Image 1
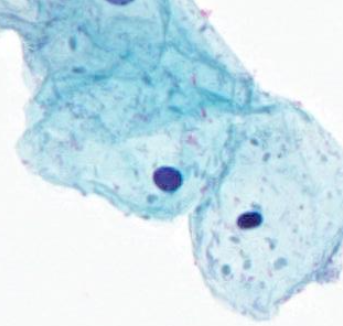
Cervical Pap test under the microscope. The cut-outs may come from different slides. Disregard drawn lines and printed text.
Superficial squamous cell(s).
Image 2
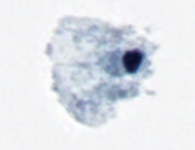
Seen here: superficial squamous cell(s) (category: normal cellular component).
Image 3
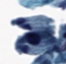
Endocervical cell(s).